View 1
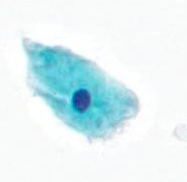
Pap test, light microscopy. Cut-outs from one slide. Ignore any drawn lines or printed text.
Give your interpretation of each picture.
Interpretation: superficial squamous cell(s).
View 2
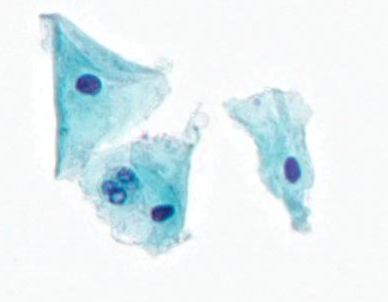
Interpretation: intermediate squamous cell(s).
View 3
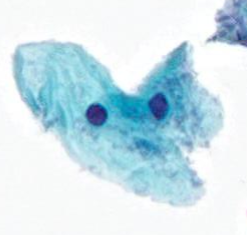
Seen here: Gardnerella vaginalis (category: organism).